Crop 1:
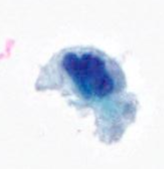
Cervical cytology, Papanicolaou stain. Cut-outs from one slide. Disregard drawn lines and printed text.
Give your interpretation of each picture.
HSIL. Category: epithelial cell abnormality, squamous.
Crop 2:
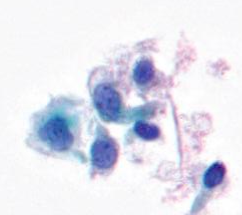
Interpretation: HSIL.
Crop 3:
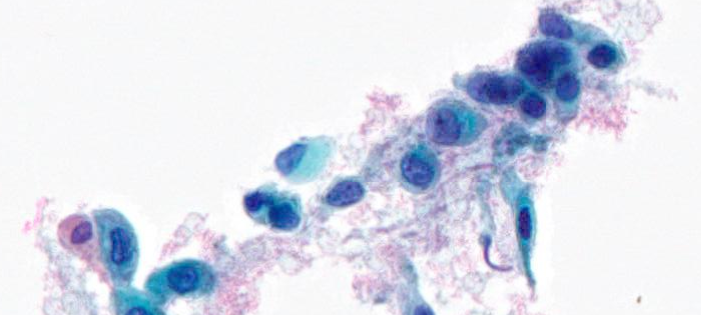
Interpretation: squamous cell carcinoma (SCC).
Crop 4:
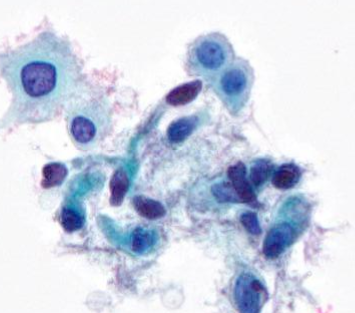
This shows squamous cell carcinoma (SCC).
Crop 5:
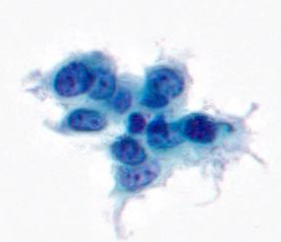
The finding here is HSIL.
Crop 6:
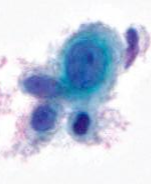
Interpretation: HSIL.